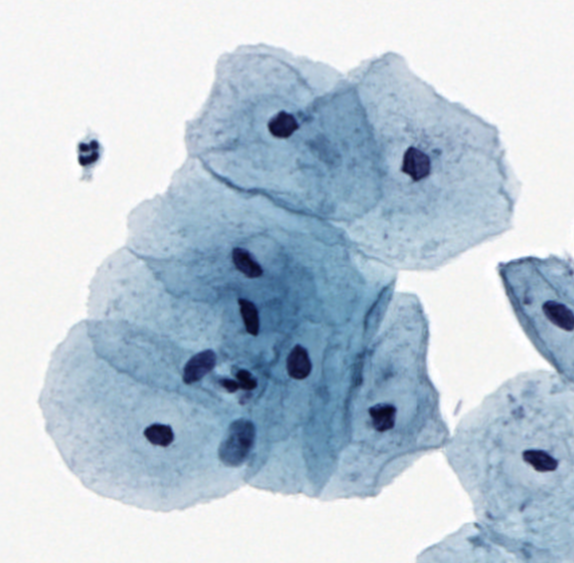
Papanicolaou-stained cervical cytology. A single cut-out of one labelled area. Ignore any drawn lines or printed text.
Interpretation: intermediate squamous cell(s).